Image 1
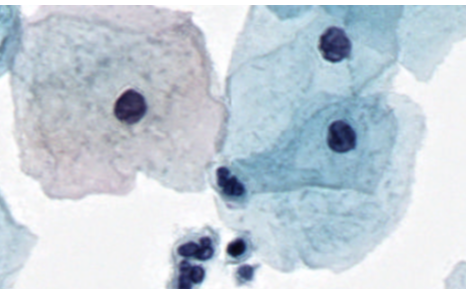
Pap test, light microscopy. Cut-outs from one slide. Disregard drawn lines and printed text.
The finding here is intermediate squamous cell(s).
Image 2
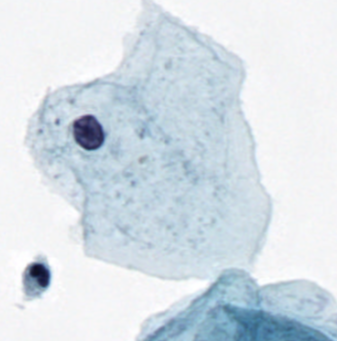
Intermediate squamous cell(s).